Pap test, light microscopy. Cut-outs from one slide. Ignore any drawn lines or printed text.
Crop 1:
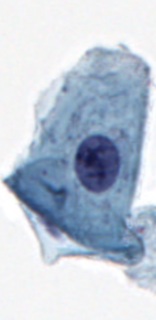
This shows ASC-US.
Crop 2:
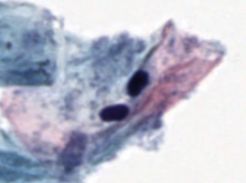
Interpretation: superficial squamous cell(s).